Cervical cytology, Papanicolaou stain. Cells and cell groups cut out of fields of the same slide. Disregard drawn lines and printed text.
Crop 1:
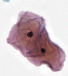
Finding: superficial squamous cell(s)
Category: normal cellular component
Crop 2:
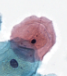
Finding: superficial squamous cell(s)
Category: normal cellular component
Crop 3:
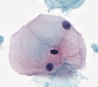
Finding: superficial squamous cell(s)
Category: normal cellular component
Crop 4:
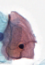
Finding: superficial squamous cell(s)
Category: normal cellular component
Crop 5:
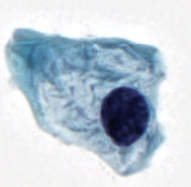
Finding: LSIL
Category: epithelial cell abnormality, squamous